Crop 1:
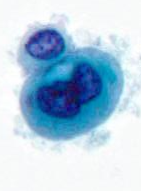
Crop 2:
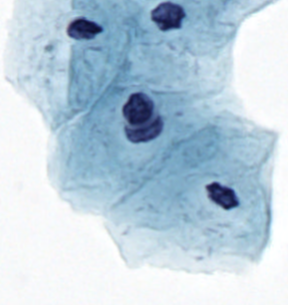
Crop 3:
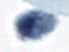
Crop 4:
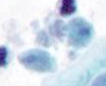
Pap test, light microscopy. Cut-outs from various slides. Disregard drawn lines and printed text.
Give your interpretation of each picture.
Crop 1: high-grade squamous intraepithelial lesion (HSIL)
Crop 2: intermediate squamous cell(s)
Crop 3: Trichomonas vaginalis
Crop 4: Trichomonas vaginalis